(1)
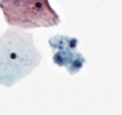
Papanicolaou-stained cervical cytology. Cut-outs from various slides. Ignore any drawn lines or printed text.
The finding here is Trichomonas vaginalis.
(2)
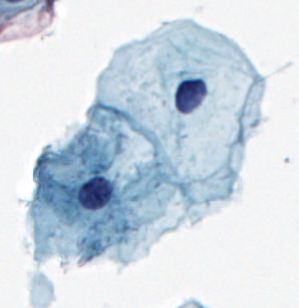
Interpretation: intermediate squamous cell(s).
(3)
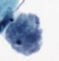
The finding here is Gardnerella vaginalis.
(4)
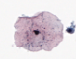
Read as superficial squamous cell(s).
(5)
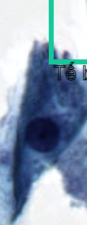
This shows intermediate squamous cell(s).